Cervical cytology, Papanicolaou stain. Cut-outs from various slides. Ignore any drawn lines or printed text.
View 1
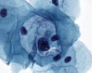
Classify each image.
Low-grade squamous intraepithelial lesion (LSIL). Category: epithelial cell abnormality, squamous.
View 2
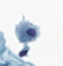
This shows squamous metaplasia.
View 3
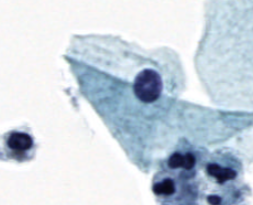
Interpretation: intermediate squamous cell(s).
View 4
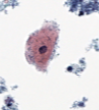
Superficial squamous cell(s). Category: normal cellular component.
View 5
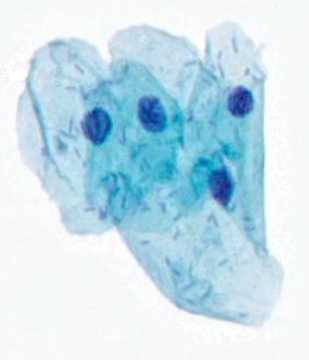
Read as intermediate squamous cell(s).